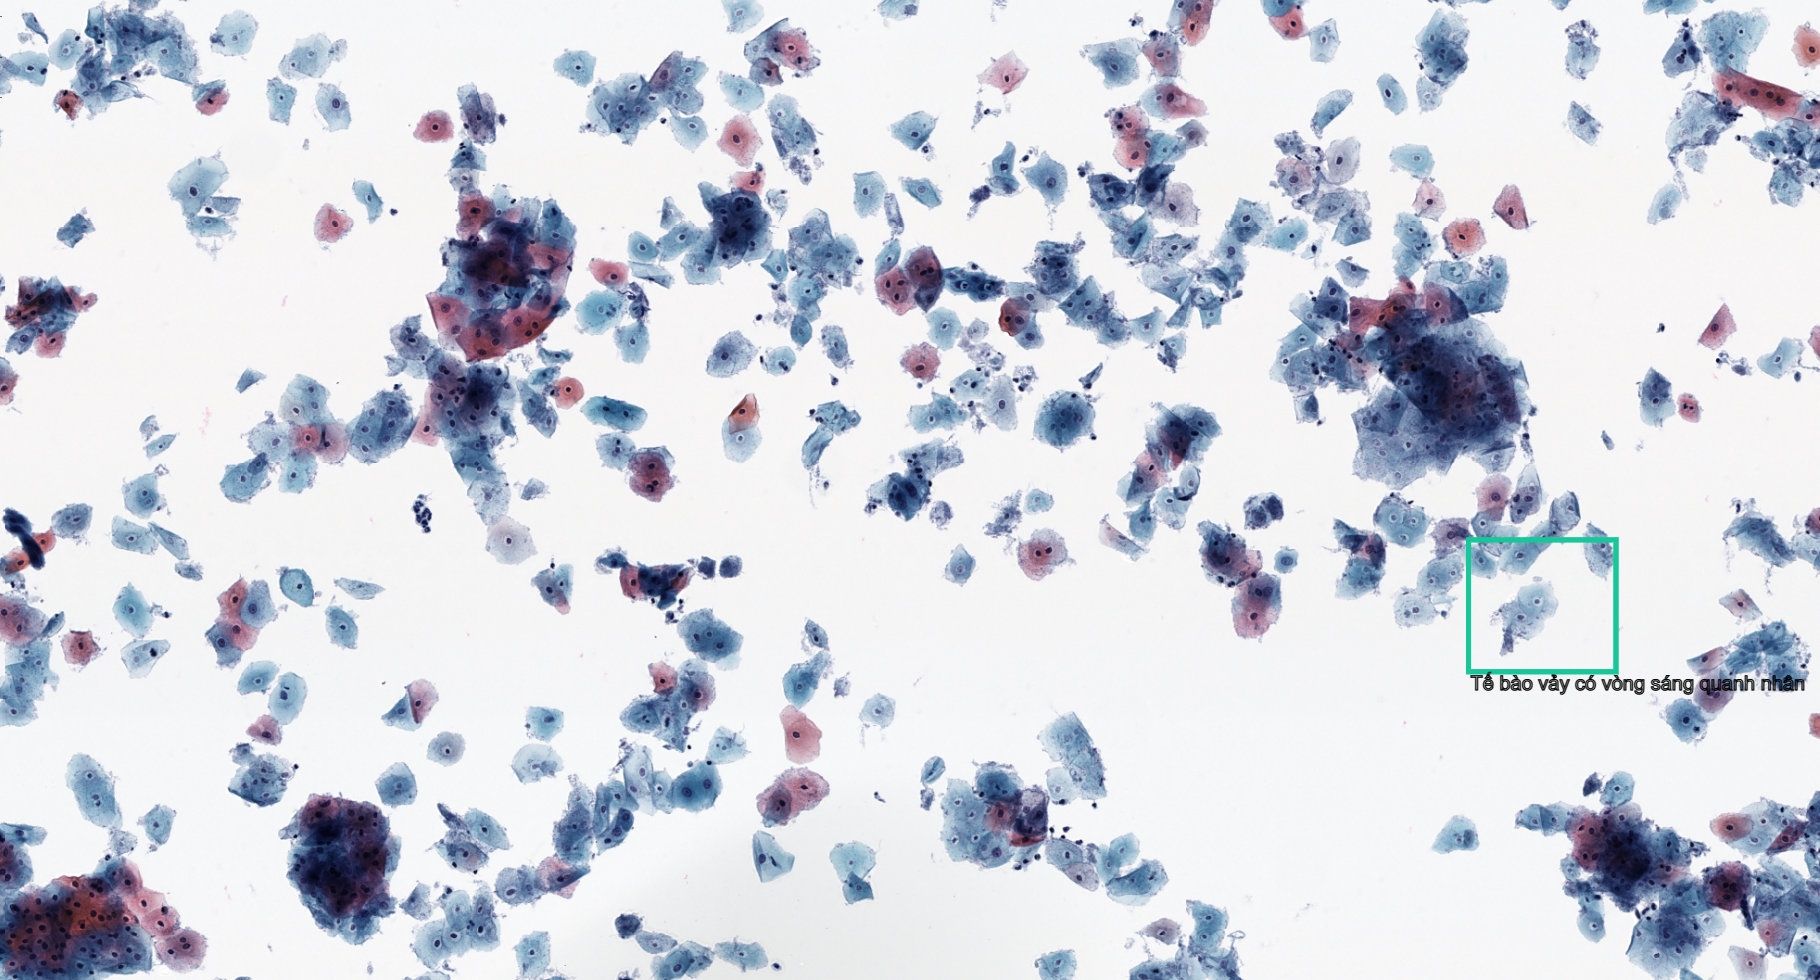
Papanicolaou-stained cervical cytology.
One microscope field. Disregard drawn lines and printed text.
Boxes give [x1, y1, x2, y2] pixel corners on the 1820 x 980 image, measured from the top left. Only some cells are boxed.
Squamous cell(s) with a perinuclear halo at [980, 511, 1106, 601]